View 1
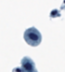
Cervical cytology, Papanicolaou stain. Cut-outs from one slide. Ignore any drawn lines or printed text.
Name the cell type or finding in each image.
Seen here: squamous metaplasia (category: non-neoplastic finding).
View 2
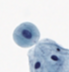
Interpretation: squamous metaplasia.
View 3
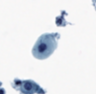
This shows squamous metaplasia.
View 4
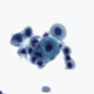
Interpretation: squamous metaplasia.